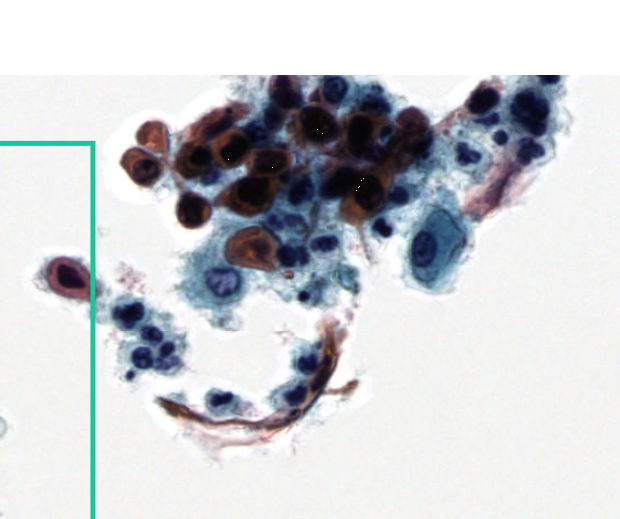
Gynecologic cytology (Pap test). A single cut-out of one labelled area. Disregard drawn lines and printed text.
The finding here is squamous cell carcinoma (SCC).